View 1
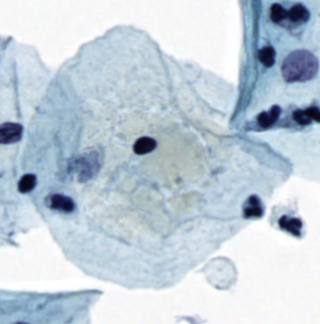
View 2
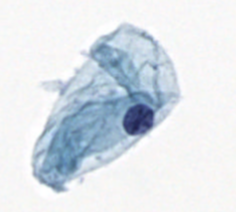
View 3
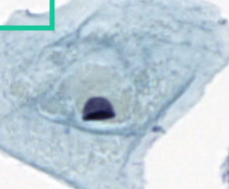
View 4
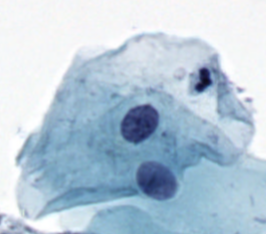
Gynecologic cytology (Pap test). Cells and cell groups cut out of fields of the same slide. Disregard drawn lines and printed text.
View 1: superficial squamous cell(s)
View 2: intermediate squamous cell(s)
View 3: intermediate squamous cell(s)
View 4: intermediate squamous cell(s)